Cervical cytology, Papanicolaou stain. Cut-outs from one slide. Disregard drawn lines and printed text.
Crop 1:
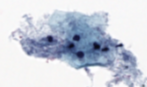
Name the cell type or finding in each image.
Read as shift in flora suggestive of bacterial vaginosis.
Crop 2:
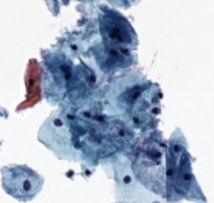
Shift in flora suggestive of bacterial vaginosis. Category: organism.
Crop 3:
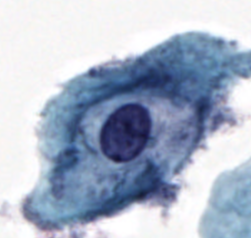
The finding here is low-grade squamous intraepithelial lesion (LSIL).
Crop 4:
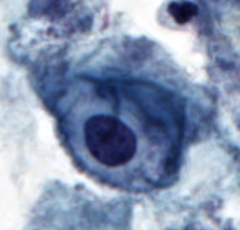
Low-grade squamous intraepithelial lesion (LSIL).
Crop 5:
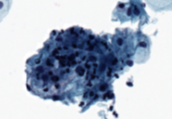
The finding here is polymorphonuclear neutrophil(s).
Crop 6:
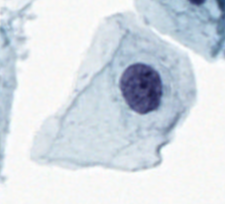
Interpretation: ASC-US.